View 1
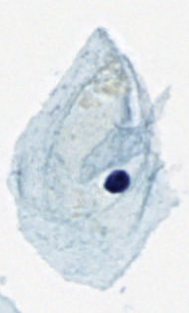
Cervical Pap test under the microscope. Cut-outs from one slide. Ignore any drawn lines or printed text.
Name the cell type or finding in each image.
The finding here is superficial squamous cell(s).
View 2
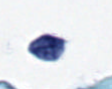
The finding here is lymphocyte(s).
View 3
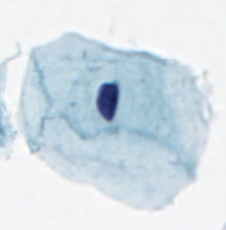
Seen here: intermediate squamous cell(s) (category: normal cellular component).
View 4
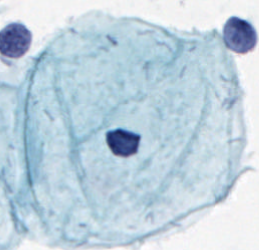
Interpretation: intermediate squamous cell(s).